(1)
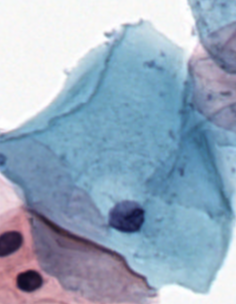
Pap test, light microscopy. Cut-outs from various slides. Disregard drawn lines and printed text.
Seen here: intermediate squamous cell(s) (category: normal cellular component).
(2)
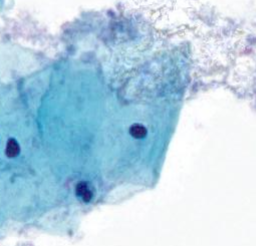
Superficial squamous cell(s). Category: normal cellular component.
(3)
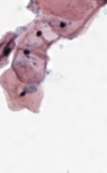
Interpretation: superficial squamous cell(s).
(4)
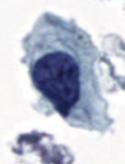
Read as atypical squamous cells, cannot exclude HSIL (ASC-H).
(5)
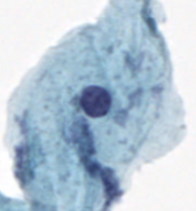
Intermediate squamous cell(s).
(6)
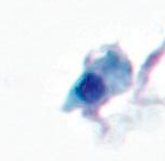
Endocervical cell(s). Category: normal cellular component.
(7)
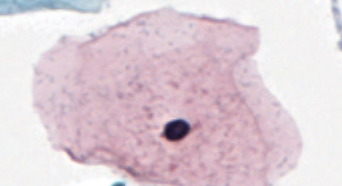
Superficial squamous cell(s). Category: normal cellular component.
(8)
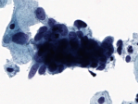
This shows HSIL.